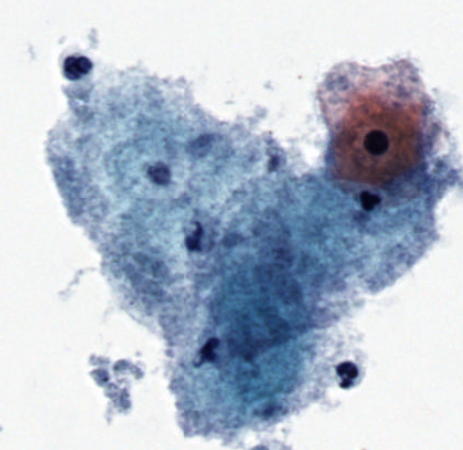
Papanicolaou-stained cervical cytology.
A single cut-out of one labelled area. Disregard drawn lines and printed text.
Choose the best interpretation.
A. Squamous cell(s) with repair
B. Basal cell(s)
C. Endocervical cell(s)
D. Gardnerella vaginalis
D. Gardnerella vaginalis